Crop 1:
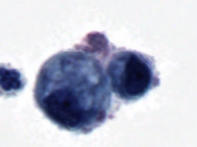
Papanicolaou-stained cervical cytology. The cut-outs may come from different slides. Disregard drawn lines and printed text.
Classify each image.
Atypical squamous cells, cannot exclude HSIL (ASC-H).
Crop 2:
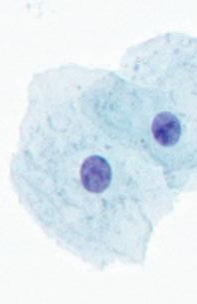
This shows intermediate squamous cell(s).
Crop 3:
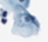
Read as squamous cell(s) with a perinuclear halo.
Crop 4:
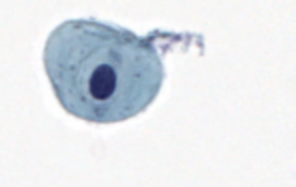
Parabasal cell(s).
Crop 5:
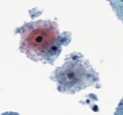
Shift in flora suggestive of bacterial vaginosis.
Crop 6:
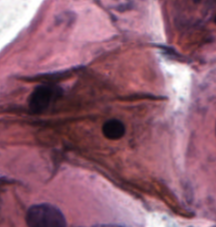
Seen here: superficial squamous cell(s) (category: normal cellular component).